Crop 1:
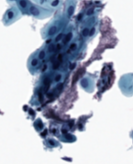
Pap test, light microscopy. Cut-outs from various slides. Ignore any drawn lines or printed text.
{"finding": "squamous metaplasia", "category": "non-neoplastic finding"}
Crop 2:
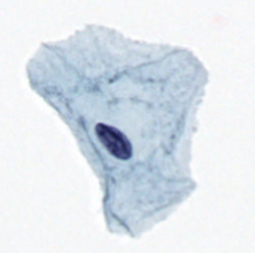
{"finding": "intermediate squamous cell(s)", "category": "normal cellular component"}
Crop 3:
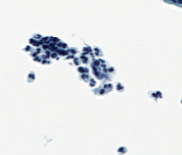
{"finding": "neutrophil(s)"}